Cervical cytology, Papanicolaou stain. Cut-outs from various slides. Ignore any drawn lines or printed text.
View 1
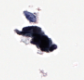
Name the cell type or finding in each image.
This shows high-grade squamous intraepithelial lesion (HSIL).
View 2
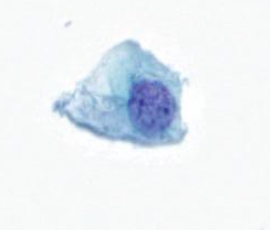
This shows parabasal cell(s).
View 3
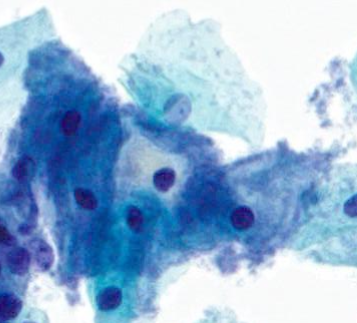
The finding here is Gardnerella vaginalis.